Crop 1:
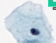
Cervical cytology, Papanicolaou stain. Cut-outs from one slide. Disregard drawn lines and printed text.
{"finding": "superficial squamous cell(s)", "category": "normal cellular component"}
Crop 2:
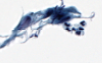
{"finding": "squamous metaplasia", "category": "non-neoplastic finding"}